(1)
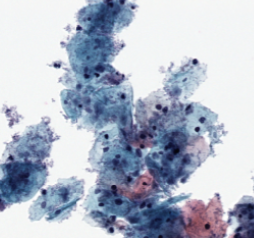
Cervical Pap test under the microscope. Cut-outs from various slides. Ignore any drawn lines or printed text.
This shows Gardnerella vaginalis (shift in flora suggestive of bacterial vaginosis).
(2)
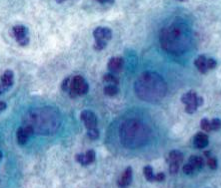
Squamous metaplasia.
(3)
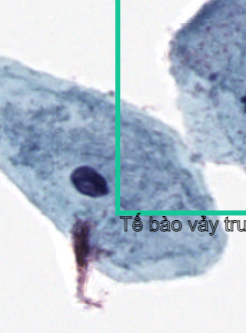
Interpretation: intermediate squamous cell(s).
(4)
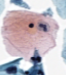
Read as superficial squamous cell(s).
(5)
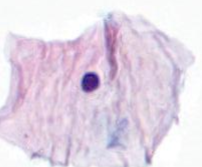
Read as superficial squamous cell(s).
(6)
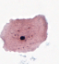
Superficial squamous cell(s). Category: normal cellular component.
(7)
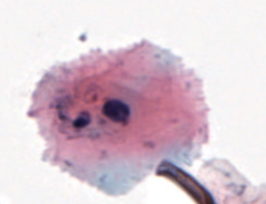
The finding here is superficial squamous cell(s).
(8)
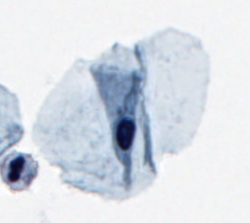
Seen here: superficial squamous cell(s) (category: normal cellular component).